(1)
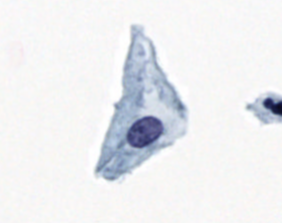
Cervical Pap test under the microscope.
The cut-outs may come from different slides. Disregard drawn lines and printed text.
{"finding": "intermediate squamous cell(s)", "category": "normal cellular component"}
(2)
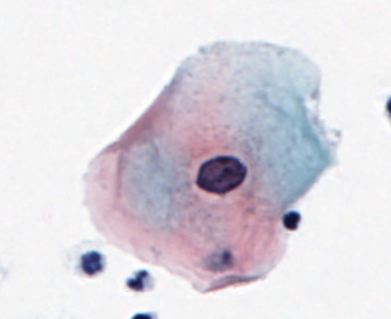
{"finding": "intermediate squamous cell(s)", "category": "normal cellular component"}
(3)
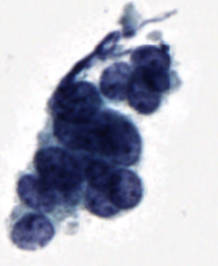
{"finding": "HSIL", "category": "epithelial cell abnormality, squamous"}